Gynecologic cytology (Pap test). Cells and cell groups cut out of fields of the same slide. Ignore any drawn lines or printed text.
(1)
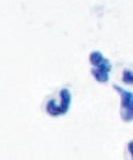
Read as polymorphonuclear neutrophil(s).
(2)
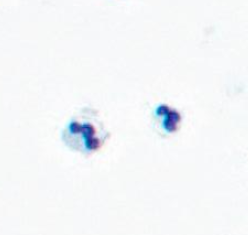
Read as polymorphonuclear neutrophil(s).
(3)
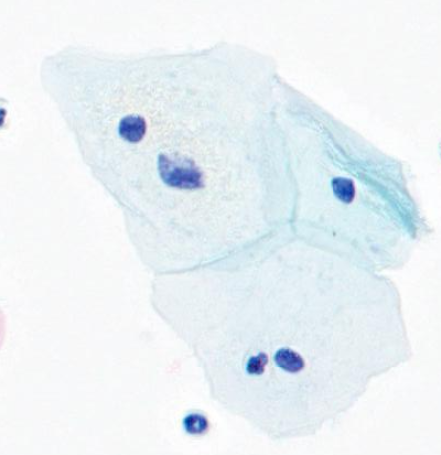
This shows superficial squamous cell(s).